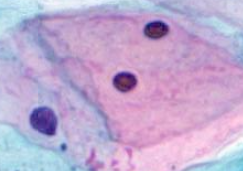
Cervical Pap test under the microscope.
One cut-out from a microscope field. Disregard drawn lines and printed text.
Finding: superficial squamous cell(s)
Category: normal cellular component